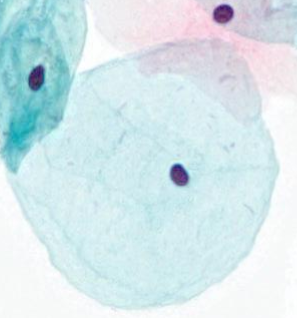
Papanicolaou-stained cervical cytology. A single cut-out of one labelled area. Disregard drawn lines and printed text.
{"finding": "superficial squamous cell(s)", "category": "normal cellular component"}